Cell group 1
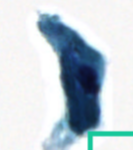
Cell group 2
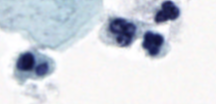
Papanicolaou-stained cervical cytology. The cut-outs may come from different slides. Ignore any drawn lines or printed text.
Cell group 1: squamous metaplasia
Cell group 2: polymorphonuclear neutrophil(s)